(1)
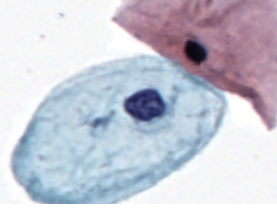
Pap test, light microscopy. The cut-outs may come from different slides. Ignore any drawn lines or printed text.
Interpretation: intermediate squamous cell(s).
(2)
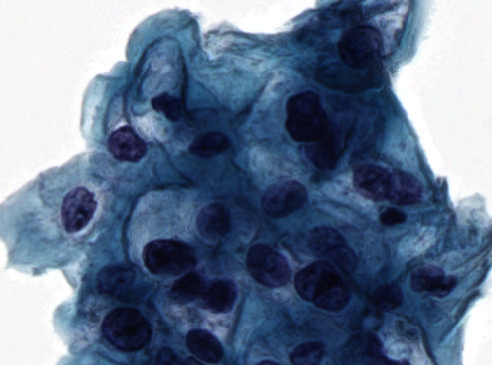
This shows low-grade squamous intraepithelial lesion (LSIL).
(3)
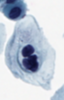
This shows atypical squamous cells of undetermined significance (ASC-US).
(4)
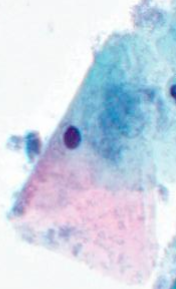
The finding here is superficial squamous cell(s).